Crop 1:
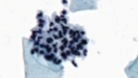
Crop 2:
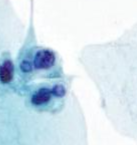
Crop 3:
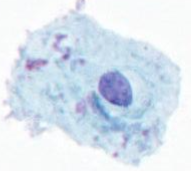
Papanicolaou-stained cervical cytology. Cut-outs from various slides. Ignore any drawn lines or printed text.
Crop 1: polymorphonuclear neutrophil(s)
Crop 2: polymorphonuclear neutrophil(s)
Crop 3: intermediate squamous cell(s)